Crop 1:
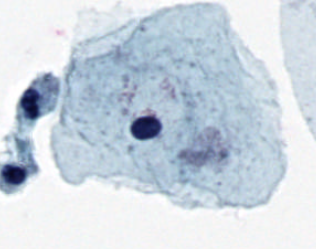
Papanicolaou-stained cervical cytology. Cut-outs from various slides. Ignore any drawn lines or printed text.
{"finding": "superficial squamous cell(s)", "category": "normal cellular component"}
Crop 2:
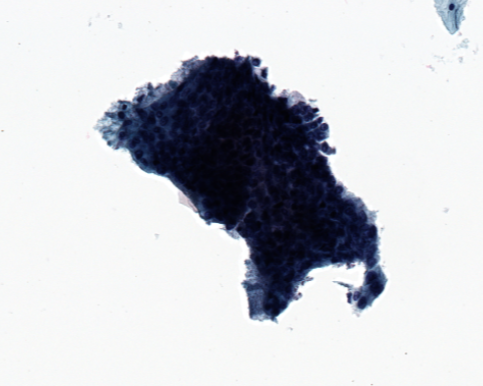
{"finding": "atypical glandular cells, favor neoplastic", "category": "epithelial cell abnormality, glandular"}
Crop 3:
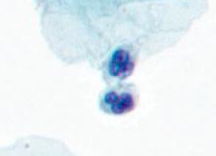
{"finding": "neutrophil(s)"}
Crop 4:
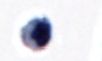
{"finding": "neutrophil(s)"}